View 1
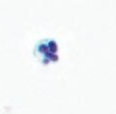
Pap test, light microscopy.
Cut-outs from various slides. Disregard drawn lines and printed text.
{"finding": "neutrophil(s)"}
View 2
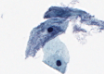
{"finding": "Gardnerella vaginalis", "category": "organism"}